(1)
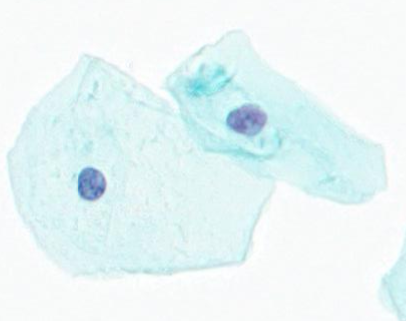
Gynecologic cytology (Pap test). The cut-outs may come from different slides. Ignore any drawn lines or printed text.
The finding here is intermediate squamous cell(s).
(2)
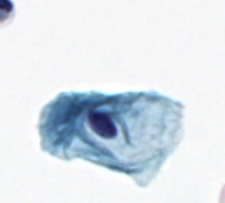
This shows atypical squamous cells of undetermined significance (ASC-US).
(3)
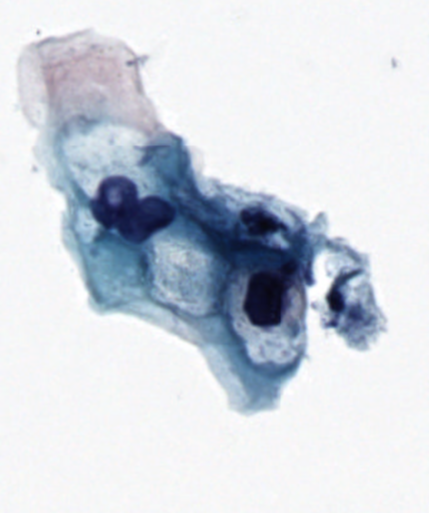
The finding here is LSIL.
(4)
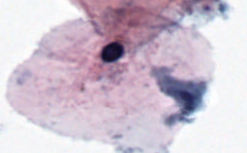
Superficial squamous cell(s).
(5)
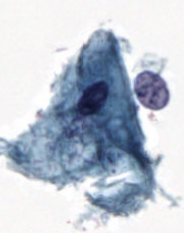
Interpretation: intermediate squamous cell(s).
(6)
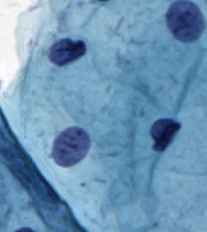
Intermediate squamous cell(s). Category: normal cellular component.